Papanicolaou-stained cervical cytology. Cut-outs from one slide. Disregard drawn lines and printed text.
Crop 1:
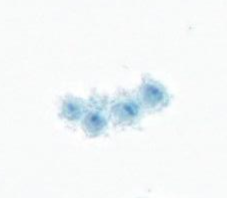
Finding: Trichomonas vaginalis
Category: organism
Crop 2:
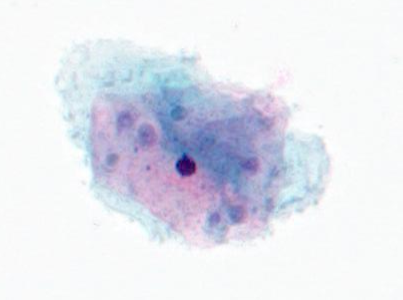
Finding: superficial squamous cell(s)
Category: normal cellular component
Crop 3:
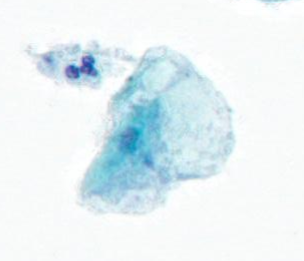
Finding: Trichomonas vaginalis
Category: organism